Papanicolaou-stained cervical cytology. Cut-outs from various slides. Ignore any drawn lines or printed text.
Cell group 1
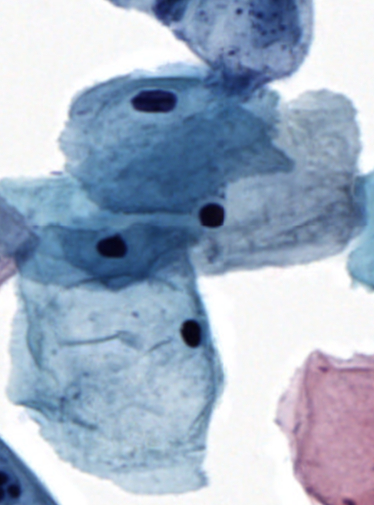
The finding here is superficial squamous cell(s).
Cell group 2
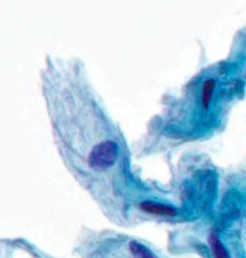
Low-grade squamous intraepithelial lesion (LSIL). Category: epithelial cell abnormality, squamous.
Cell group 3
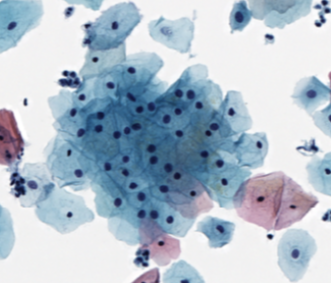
Read as intermediate squamous cell(s).
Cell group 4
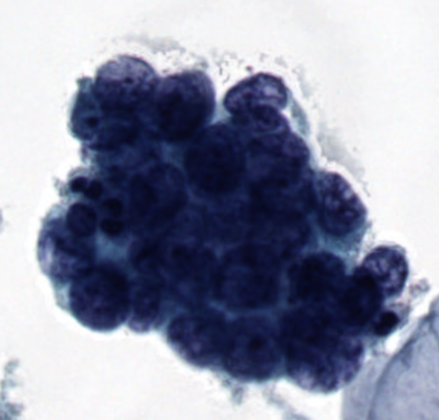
Interpretation: adenocarcinoma in situ (AIS).